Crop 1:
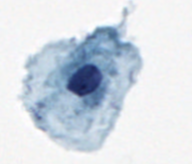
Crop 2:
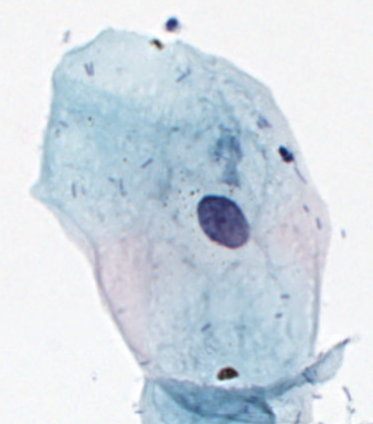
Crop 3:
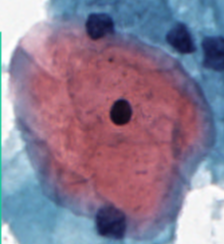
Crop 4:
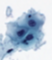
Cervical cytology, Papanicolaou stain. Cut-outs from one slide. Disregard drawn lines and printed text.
Crop 1: intermediate squamous cell(s)
Crop 2: intermediate squamous cell(s)
Crop 3: superficial squamous cell(s)
Crop 4: squamous metaplasia